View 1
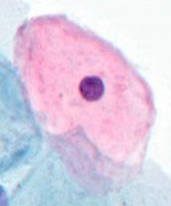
Cervical cytology, Papanicolaou stain.
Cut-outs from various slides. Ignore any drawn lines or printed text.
The finding here is superficial squamous cell(s).
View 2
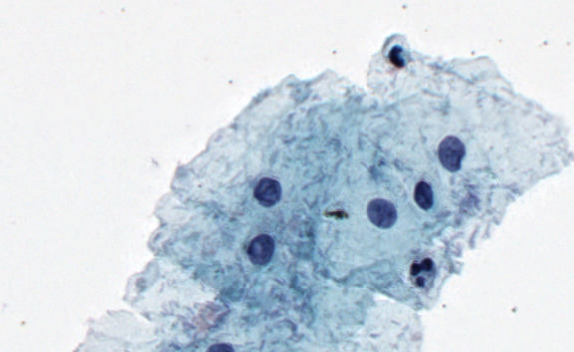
This shows intermediate squamous cell(s).
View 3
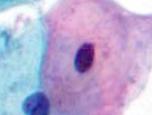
This shows superficial squamous cell(s).
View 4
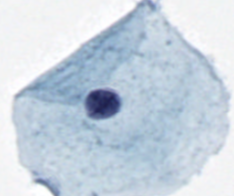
Interpretation: intermediate squamous cell(s).
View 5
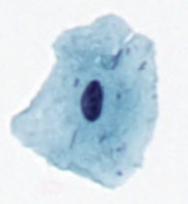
Intermediate squamous cell(s).
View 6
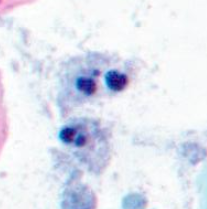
This shows polymorphonuclear neutrophil(s).
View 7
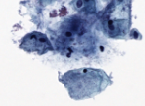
Gardnerella vaginalis (shift in flora suggestive of bacterial vaginosis).
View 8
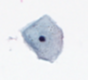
Interpretation: superficial squamous cell(s).